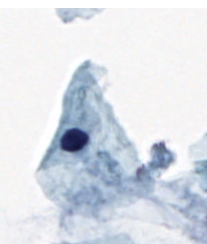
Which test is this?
Papanicolaou-stained cervical cytology.
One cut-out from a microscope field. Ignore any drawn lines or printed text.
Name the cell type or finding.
Interpretation: intermediate squamous cell(s).